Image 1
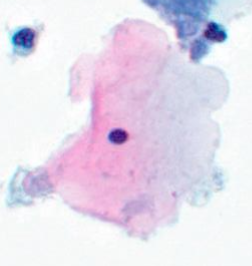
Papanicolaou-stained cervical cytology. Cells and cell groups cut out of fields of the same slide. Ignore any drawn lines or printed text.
Finding: superficial squamous cell(s)
Category: normal cellular component
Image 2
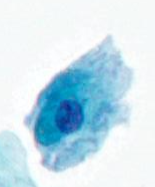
Finding: intermediate squamous cell(s)
Category: normal cellular component
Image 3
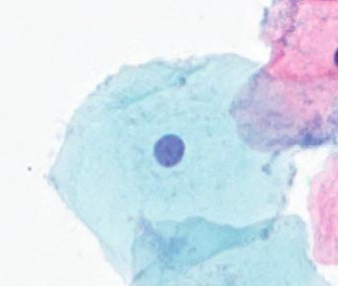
Finding: intermediate squamous cell(s)
Category: normal cellular component
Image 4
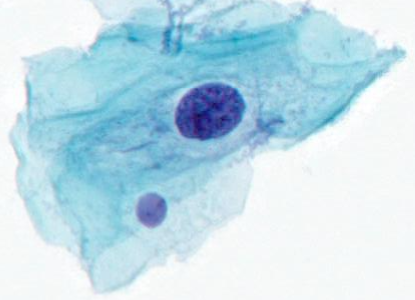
Finding: atypical squamous cells of undetermined significance (ASC-US)
Category: epithelial cell abnormality, squamous